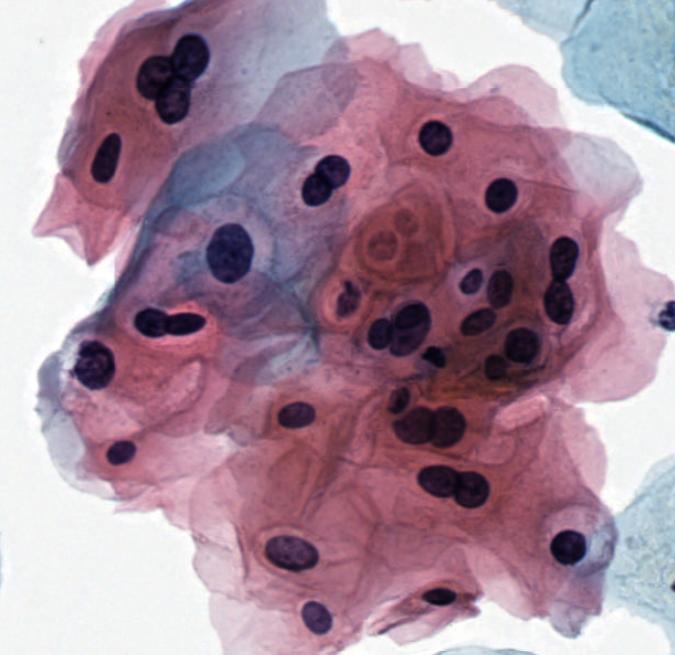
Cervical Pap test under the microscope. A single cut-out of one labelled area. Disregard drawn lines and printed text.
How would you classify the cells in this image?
ASC-US.